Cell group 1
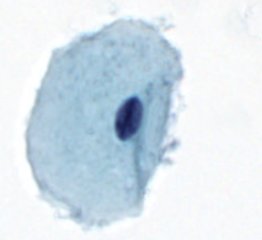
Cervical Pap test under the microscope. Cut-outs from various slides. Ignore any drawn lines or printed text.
Intermediate squamous cell(s).
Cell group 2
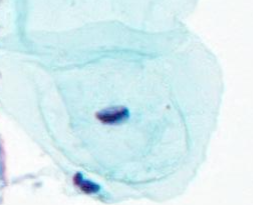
The finding here is superficial squamous cell(s).
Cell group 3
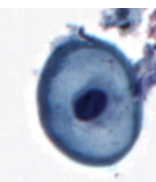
Read as ASC-US.
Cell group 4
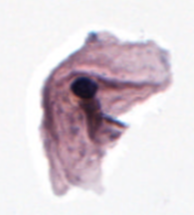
Interpretation: superficial squamous cell(s).
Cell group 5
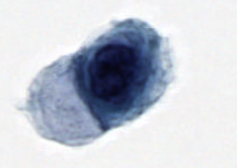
Interpretation: endocervical glandular cell(s).
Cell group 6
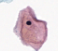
Superficial squamous cell(s).
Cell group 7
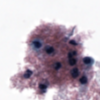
Read as Gardnerella vaginalis (shift in flora suggestive of bacterial vaginosis).
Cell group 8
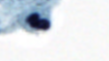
Interpretation: polymorphonuclear neutrophil(s).